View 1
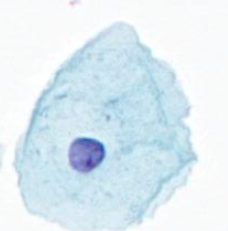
Cervical cytology, Papanicolaou stain.
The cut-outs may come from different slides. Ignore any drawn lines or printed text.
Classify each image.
Interpretation: intermediate squamous cell(s).
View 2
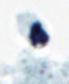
Interpretation: neutrophil(s).
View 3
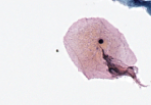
This shows superficial squamous cell(s).
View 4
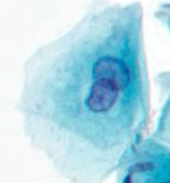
Intermediate squamous cell(s). Category: normal cellular component.
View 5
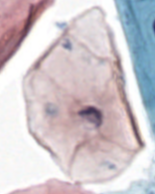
Read as superficial squamous cell(s).